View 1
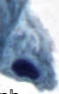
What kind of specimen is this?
Cervical cytology, Papanicolaou stain.
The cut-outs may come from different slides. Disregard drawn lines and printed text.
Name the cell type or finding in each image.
Intermediate squamous cell(s).
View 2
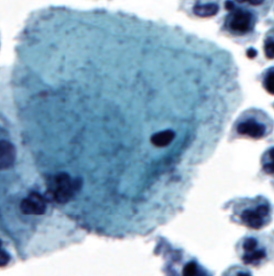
Seen here: superficial squamous cell(s) (category: normal cellular component).
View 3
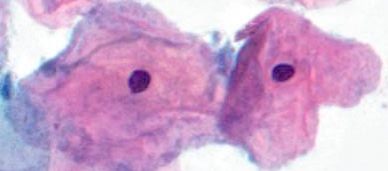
Seen here: superficial squamous cell(s) (category: normal cellular component).
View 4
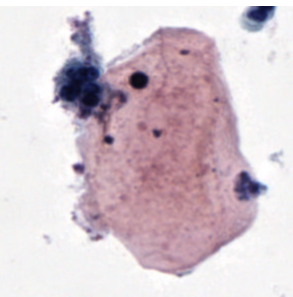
Superficial squamous cell(s). Category: normal cellular component.
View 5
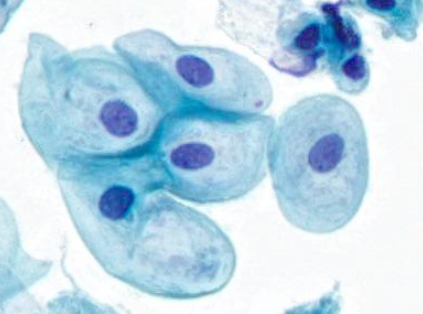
Interpretation: intermediate squamous cell(s).